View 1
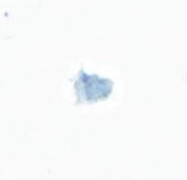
Pap test, light microscopy.
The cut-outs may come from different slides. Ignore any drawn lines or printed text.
This shows Trichomonas vaginalis.
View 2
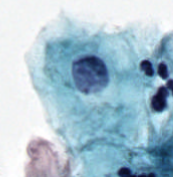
Interpretation: intermediate squamous cell(s).
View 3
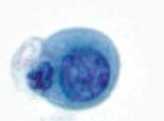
Squamous metaplasia. Category: non-neoplastic finding.
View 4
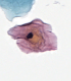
Read as superficial squamous cell(s).